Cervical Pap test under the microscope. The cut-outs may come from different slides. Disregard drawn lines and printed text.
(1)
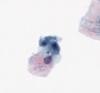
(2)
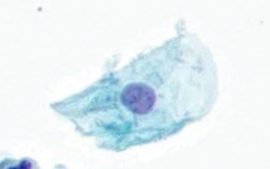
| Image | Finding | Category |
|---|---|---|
| 1 | Trichomonas vaginalis | organism |
| 2 | intermediate squamous cell(s) | normal cellular component |